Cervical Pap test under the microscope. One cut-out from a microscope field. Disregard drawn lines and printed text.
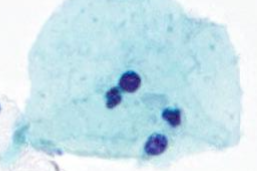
{"finding": "superficial squamous cell(s)", "category": "normal cellular component"}